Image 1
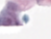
Papanicolaou-stained cervical cytology.
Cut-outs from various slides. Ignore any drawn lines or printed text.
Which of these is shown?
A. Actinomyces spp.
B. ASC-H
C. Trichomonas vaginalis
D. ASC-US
C. Trichomonas vaginalis
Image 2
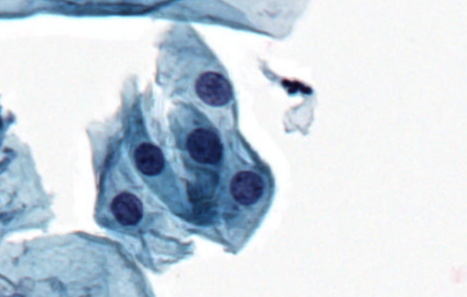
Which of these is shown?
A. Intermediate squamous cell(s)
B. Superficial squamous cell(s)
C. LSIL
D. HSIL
A. Intermediate squamous cell(s)